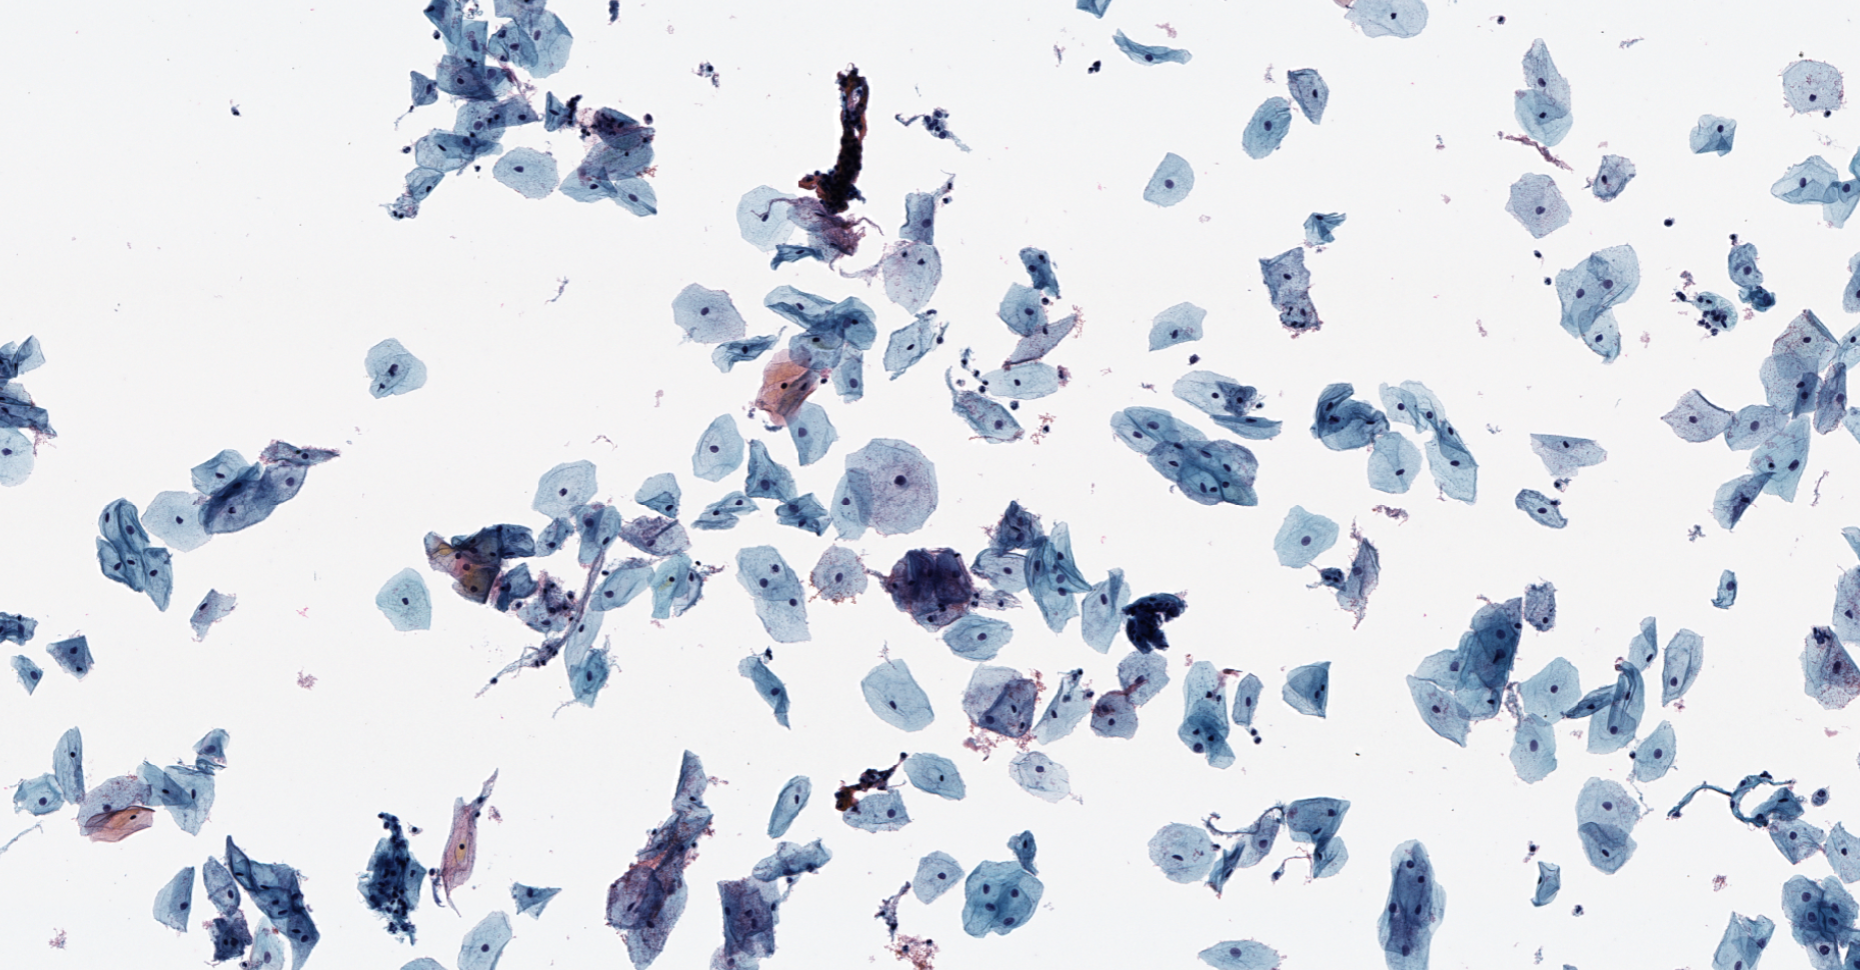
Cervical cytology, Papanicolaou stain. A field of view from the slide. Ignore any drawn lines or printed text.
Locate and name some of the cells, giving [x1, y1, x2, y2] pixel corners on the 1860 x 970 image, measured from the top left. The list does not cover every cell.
1. Intermediate squamous cell(s): [67, 407, 346, 615]
2. Intermediate squamous cell(s): [350, 329, 463, 409]
3. Intermediate squamous cell(s): [363, 553, 447, 640]
4. Intermediate squamous cell(s): [518, 445, 623, 530]
5. Intermediate squamous cell(s): [664, 282, 753, 357]
6. Intermediate squamous cell(s): [824, 412, 959, 543]
7. Intermediate squamous cell(s): [848, 644, 955, 741]
8. Intermediate squamous cell(s): [1097, 276, 1277, 531]
9. Intermediate squamous cell(s): [1137, 143, 1200, 217]
10. Intermediate squamous cell(s): [1225, 55, 1340, 178]
11. Intermediate squamous cell(s): [1303, 357, 1502, 513]
12. Intermediate squamous cell(s): [1400, 569, 1703, 843]
13. Intermediate squamous cell(s): [1504, 28, 1584, 159]
14. Intermediate squamous cell(s): [1541, 233, 1664, 370]
15. Intermediate squamous cell(s): [1670, 95, 1755, 172]
16. Intermediate squamous cell(s): [1775, 45, 1847, 126]